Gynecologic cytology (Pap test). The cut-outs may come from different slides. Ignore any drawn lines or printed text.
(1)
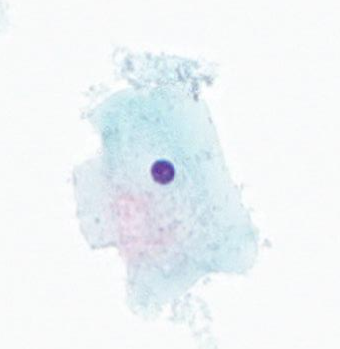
{"finding": "superficial squamous cell(s)", "category": "normal cellular component"}
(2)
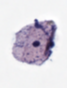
{"finding": "superficial squamous cell(s)", "category": "normal cellular component"}
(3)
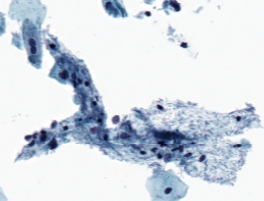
{"finding": "neutrophil(s)"}
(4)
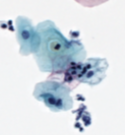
{"finding": "Candida spp.", "category": "organism"}
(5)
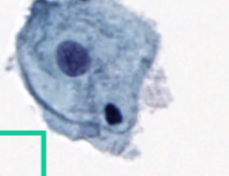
{"finding": "intermediate squamous cell(s)", "category": "normal cellular component"}
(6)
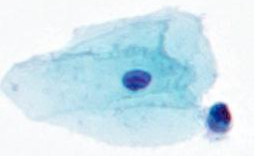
{"finding": "intermediate squamous cell(s)", "category": "normal cellular component"}